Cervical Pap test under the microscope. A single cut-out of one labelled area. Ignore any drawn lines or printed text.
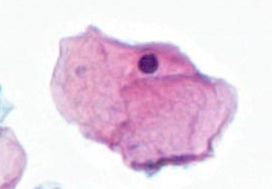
{"finding": "superficial squamous cell(s)", "category": "normal cellular component"}